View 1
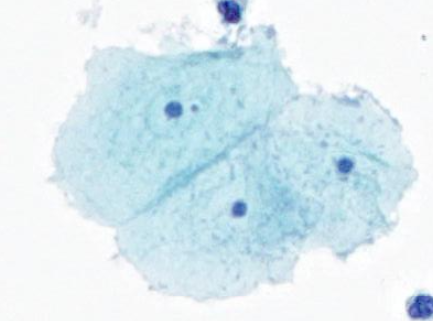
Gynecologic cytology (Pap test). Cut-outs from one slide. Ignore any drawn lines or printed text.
This shows superficial squamous cell(s).
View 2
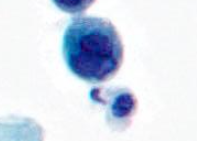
Cell(s) infected with herpes simplex virus (HSV). Category: organism.
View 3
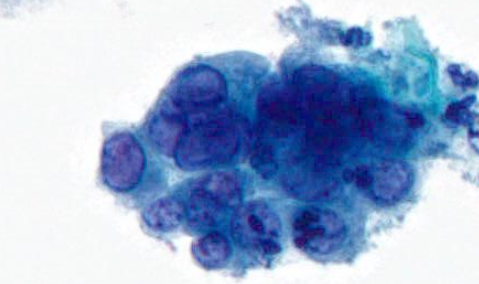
Seen here: cell(s) infected with herpes simplex virus (HSV) (category: organism).
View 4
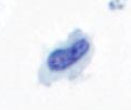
Histiocyte(s).
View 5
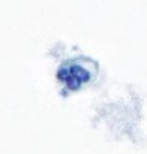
Read as neutrophil(s).
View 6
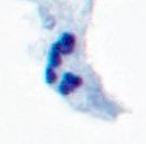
Interpretation: neutrophil(s).
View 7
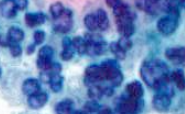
Neutrophil(s).
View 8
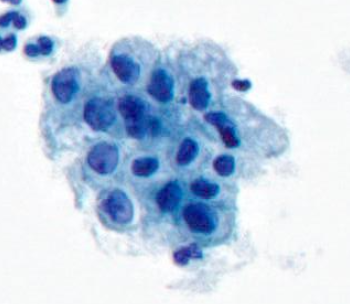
Endocervical cell(s).